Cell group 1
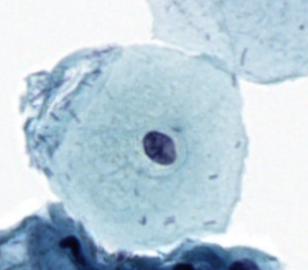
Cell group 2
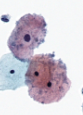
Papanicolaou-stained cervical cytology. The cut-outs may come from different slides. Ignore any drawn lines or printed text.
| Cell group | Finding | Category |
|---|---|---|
| 1 | intermediate squamous cell(s) | normal cellular component |
| 2 | superficial squamous cell(s) | normal cellular component |